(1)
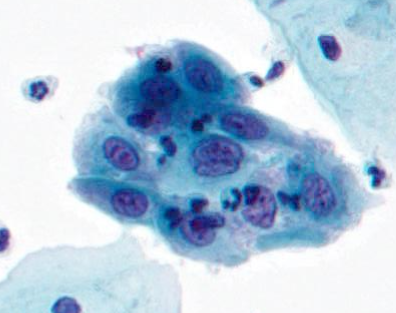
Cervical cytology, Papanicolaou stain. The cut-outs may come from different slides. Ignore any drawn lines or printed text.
Finding: squamous cell(s) with repair
Category: non-neoplastic finding
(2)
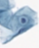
Finding: squamous cell(s) with a perinuclear halo
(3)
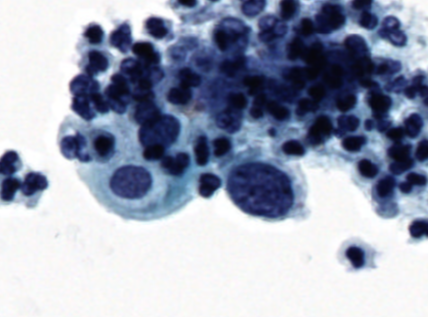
Finding: HSIL
Category: epithelial cell abnormality, squamous
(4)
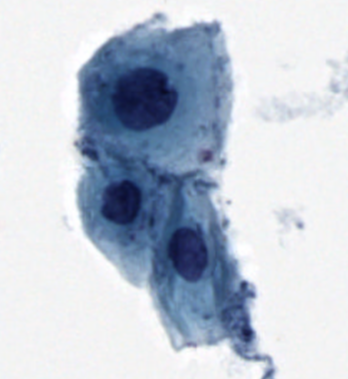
Finding: squamous cell(s) with repair
Category: non-neoplastic finding
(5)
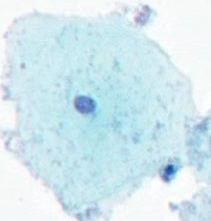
Finding: superficial squamous cell(s)
Category: normal cellular component
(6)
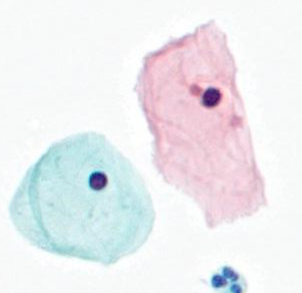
Finding: superficial squamous cell(s)
Category: normal cellular component
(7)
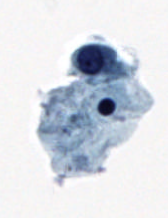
Finding: superficial squamous cell(s)
Category: normal cellular component
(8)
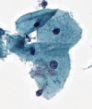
Finding: intermediate squamous cell(s)
Category: normal cellular component